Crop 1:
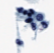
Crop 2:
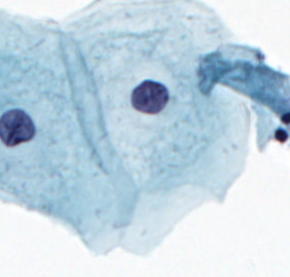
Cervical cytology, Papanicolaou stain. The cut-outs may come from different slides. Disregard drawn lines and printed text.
Crop 1: polymorphonuclear neutrophil(s)
Crop 2: intermediate squamous cell(s)